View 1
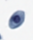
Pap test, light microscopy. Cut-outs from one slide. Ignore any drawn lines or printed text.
Finding: parabasal cell(s)
Category: normal cellular component
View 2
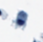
Finding: endocervical cell(s)
Category: normal cellular component
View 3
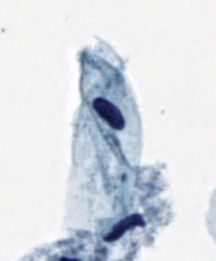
Finding: superficial squamous cell(s)
Category: normal cellular component
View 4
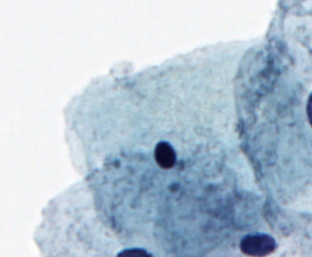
Finding: superficial squamous cell(s)
Category: normal cellular component
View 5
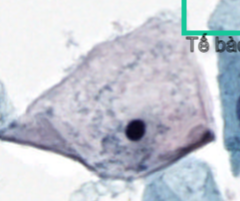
Finding: superficial squamous cell(s)
Category: normal cellular component
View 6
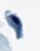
Finding: squamous metaplasia
Category: non-neoplastic finding